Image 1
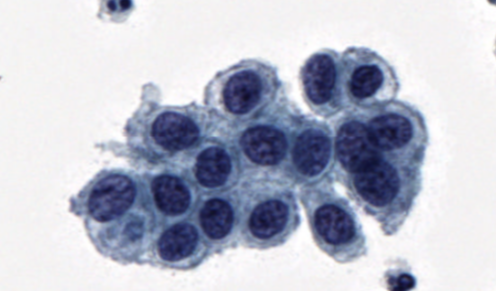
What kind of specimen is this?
Cervical Pap test under the microscope.
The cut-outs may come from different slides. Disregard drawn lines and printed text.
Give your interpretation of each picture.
Interpretation: HSIL.
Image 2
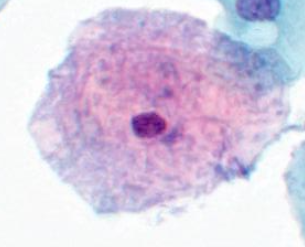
Interpretation: Gardnerella vaginalis.
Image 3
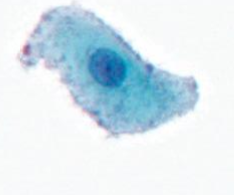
Interpretation: Gardnerella vaginalis.
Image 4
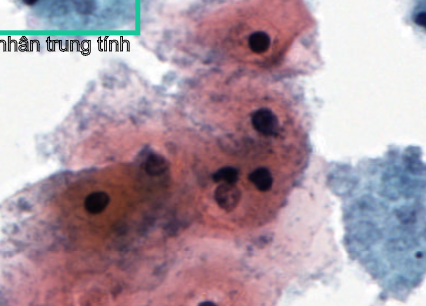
Interpretation: Gardnerella vaginalis.